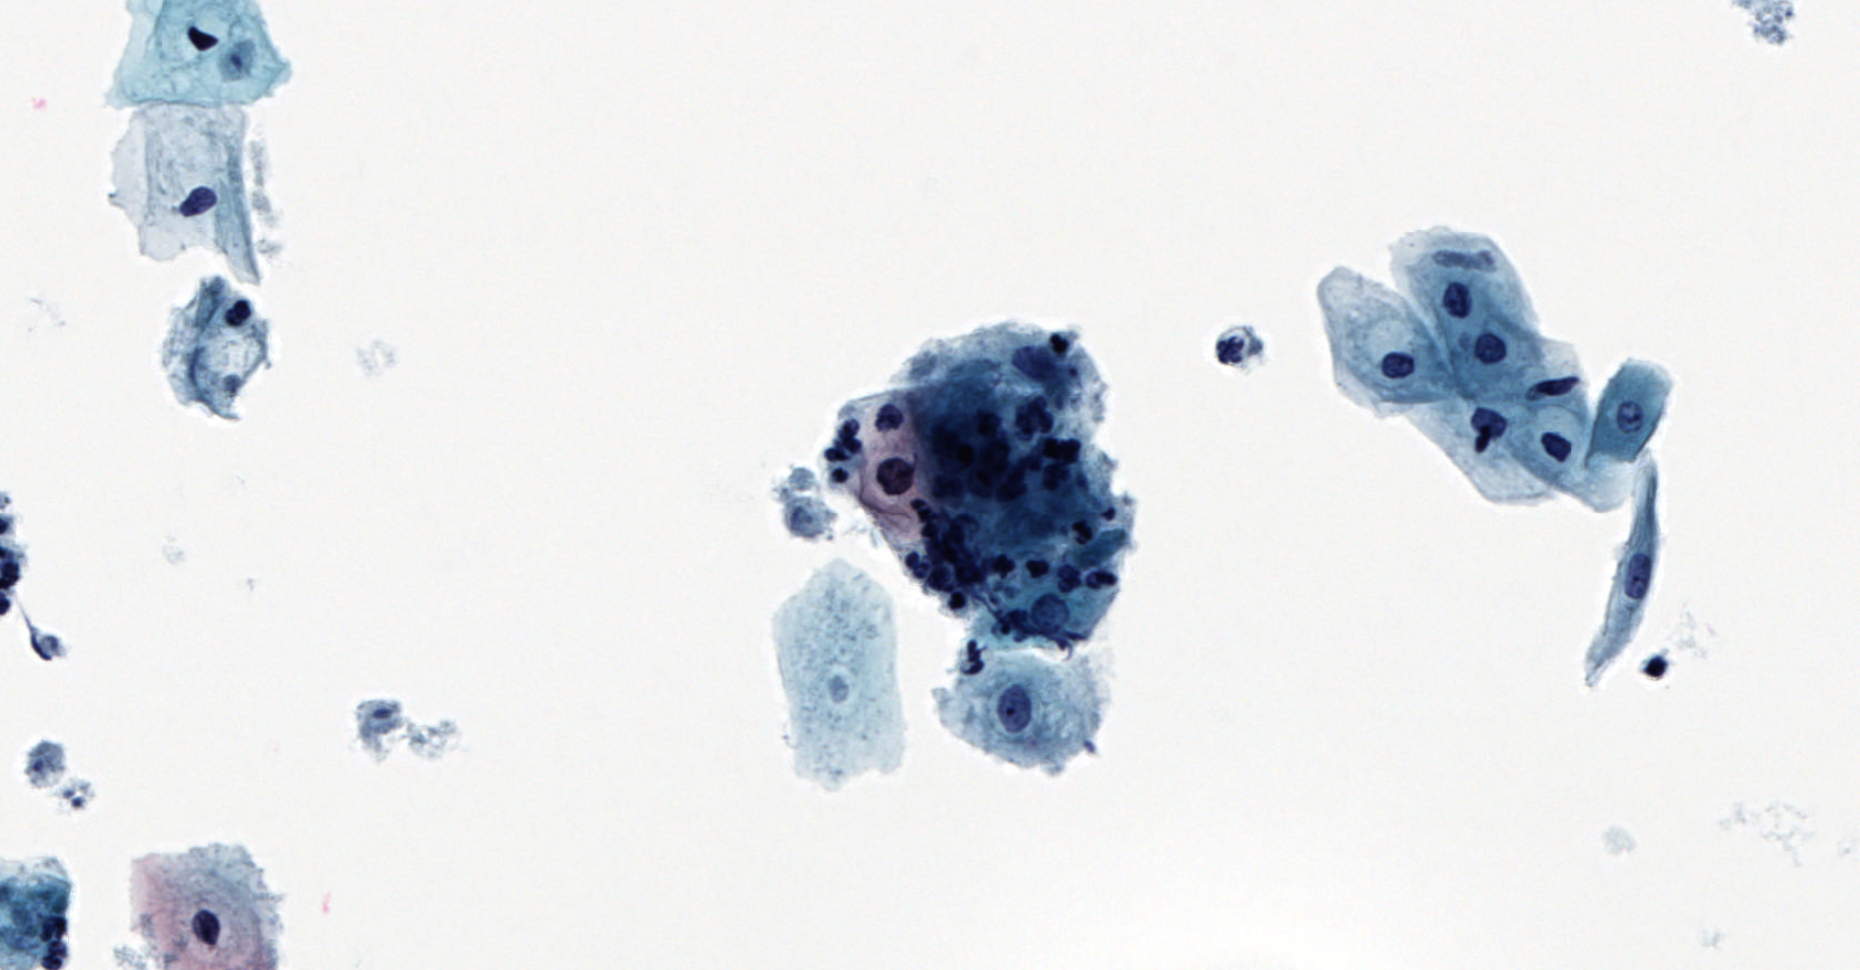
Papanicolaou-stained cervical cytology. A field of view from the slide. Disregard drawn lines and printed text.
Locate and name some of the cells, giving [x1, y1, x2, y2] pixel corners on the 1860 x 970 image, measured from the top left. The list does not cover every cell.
- [931, 606, 1128, 777]: intermediate squamous cell(s)
- [1283, 193, 1772, 624]: intermediate squamous cell(s)